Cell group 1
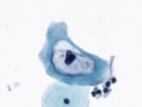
Pap test, light microscopy.
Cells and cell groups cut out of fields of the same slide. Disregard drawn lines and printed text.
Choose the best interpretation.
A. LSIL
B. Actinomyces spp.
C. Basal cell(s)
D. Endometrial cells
A. LSIL
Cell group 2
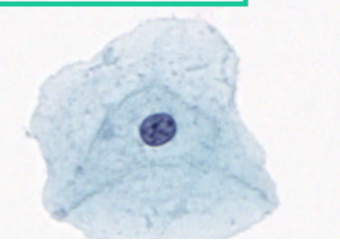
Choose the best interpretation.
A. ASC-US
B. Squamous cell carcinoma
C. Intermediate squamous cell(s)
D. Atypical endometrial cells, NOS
C. Intermediate squamous cell(s)